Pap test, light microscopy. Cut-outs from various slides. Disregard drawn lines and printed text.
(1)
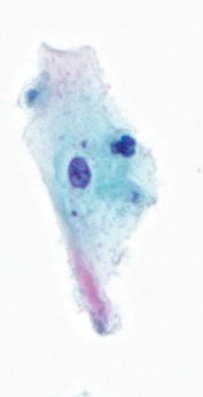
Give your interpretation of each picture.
Seen here: Trichomonas vaginalis (category: organism).
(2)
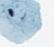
The finding here is superficial squamous cell(s).
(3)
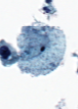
The finding here is Gardnerella vaginalis (shift in flora suggestive of bacterial vaginosis).
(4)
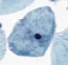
Gardnerella vaginalis (shift in flora suggestive of bacterial vaginosis). Category: organism.
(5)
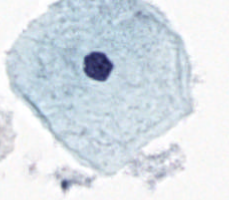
Superficial squamous cell(s).
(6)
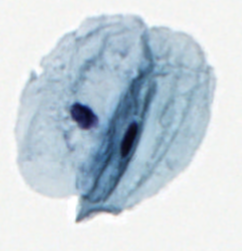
Seen here: superficial squamous cell(s) (category: normal cellular component).
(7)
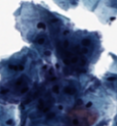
The finding here is Gardnerella vaginalis (shift in flora suggestive of bacterial vaginosis).
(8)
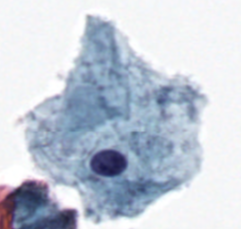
Intermediate squamous cell(s). Category: normal cellular component.